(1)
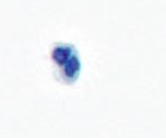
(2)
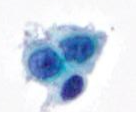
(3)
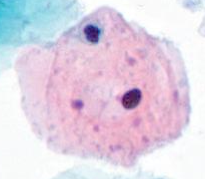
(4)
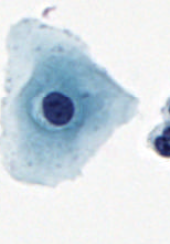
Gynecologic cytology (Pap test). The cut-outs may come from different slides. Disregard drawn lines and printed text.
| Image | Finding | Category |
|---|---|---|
| 1 | polymorphonuclear neutrophil(s) | - |
| 2 | HSIL | epithelial cell abnormality, squamous |
| 3 | superficial squamous cell(s) | normal cellular component |
| 4 | intermediate squamous cell(s) | normal cellular component |